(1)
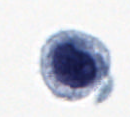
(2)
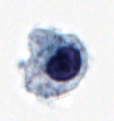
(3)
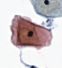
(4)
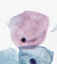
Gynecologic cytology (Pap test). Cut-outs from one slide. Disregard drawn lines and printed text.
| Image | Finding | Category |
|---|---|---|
| 1 | HSIL | epithelial cell abnormality, squamous |
| 2 | atypical squamous cells, cannot exclude HSIL (ASC-H) | epithelial cell abnormality, squamous |
| 3 | superficial squamous cell(s) | normal cellular component |
| 4 | superficial squamous cell(s) | normal cellular component |